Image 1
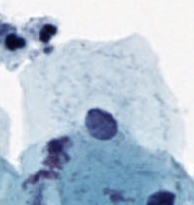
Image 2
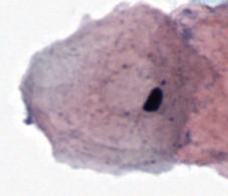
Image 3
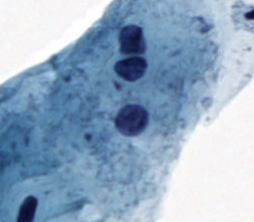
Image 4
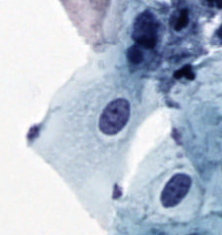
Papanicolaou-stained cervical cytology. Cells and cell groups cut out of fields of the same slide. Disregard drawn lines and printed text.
Image 1: intermediate squamous cell(s)
Image 2: superficial squamous cell(s)
Image 3: intermediate squamous cell(s)
Image 4: squamous cell(s) with a perinuclear halo